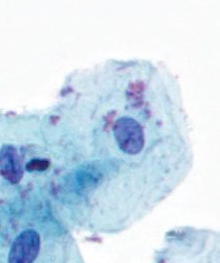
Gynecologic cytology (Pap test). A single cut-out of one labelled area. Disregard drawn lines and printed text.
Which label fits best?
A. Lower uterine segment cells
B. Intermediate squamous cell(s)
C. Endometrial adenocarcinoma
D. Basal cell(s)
B. Intermediate squamous cell(s)